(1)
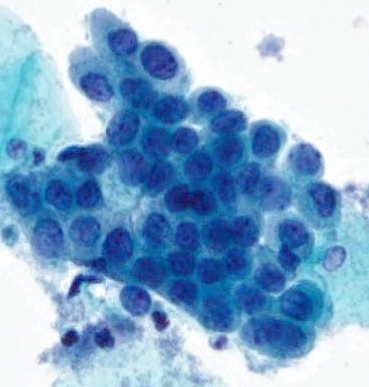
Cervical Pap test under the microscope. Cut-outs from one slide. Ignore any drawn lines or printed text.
Finding: endocervical cell(s)
Category: normal cellular component
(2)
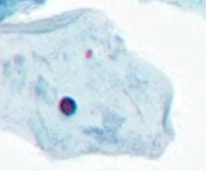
Finding: superficial squamous cell(s)
Category: normal cellular component
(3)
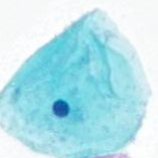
Finding: superficial squamous cell(s)
Category: normal cellular component
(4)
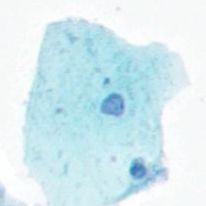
Finding: intermediate squamous cell(s)
Category: normal cellular component
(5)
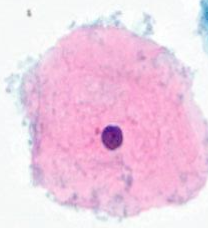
Finding: superficial squamous cell(s)
Category: normal cellular component